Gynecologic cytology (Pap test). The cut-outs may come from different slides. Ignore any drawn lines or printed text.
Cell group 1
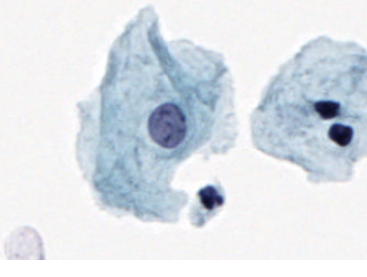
Finding: intermediate squamous cell(s)
Category: normal cellular component
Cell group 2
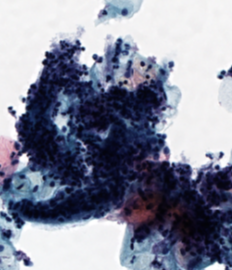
Finding: endocervical cell(s)
Category: normal cellular component
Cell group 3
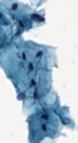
Finding: fungal organisms morphologically consistent with Candida spp.
Category: organism